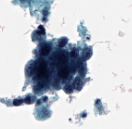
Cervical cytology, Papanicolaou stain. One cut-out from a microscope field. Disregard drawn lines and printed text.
Seen here: HSIL (category: epithelial cell abnormality, squamous).